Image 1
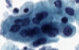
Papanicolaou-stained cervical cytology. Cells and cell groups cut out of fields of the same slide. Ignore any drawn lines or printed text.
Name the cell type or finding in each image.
ASC-H. Category: epithelial cell abnormality, squamous.
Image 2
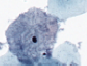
The finding here is Gardnerella vaginalis.